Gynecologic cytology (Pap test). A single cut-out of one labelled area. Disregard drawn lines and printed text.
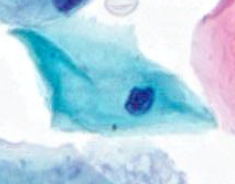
Seen here: superficial squamous cell(s) (category: normal cellular component).